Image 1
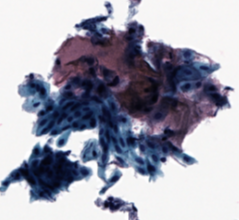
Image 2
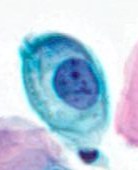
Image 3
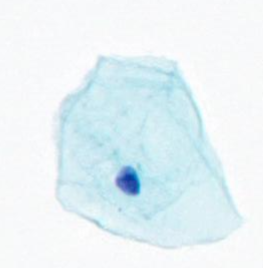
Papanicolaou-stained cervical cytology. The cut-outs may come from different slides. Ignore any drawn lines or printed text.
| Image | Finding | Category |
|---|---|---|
| 1 | squamous metaplasia | non-neoplastic finding |
| 2 | LSIL | epithelial cell abnormality, squamous |
| 3 | intermediate squamous cell(s) | normal cellular component |